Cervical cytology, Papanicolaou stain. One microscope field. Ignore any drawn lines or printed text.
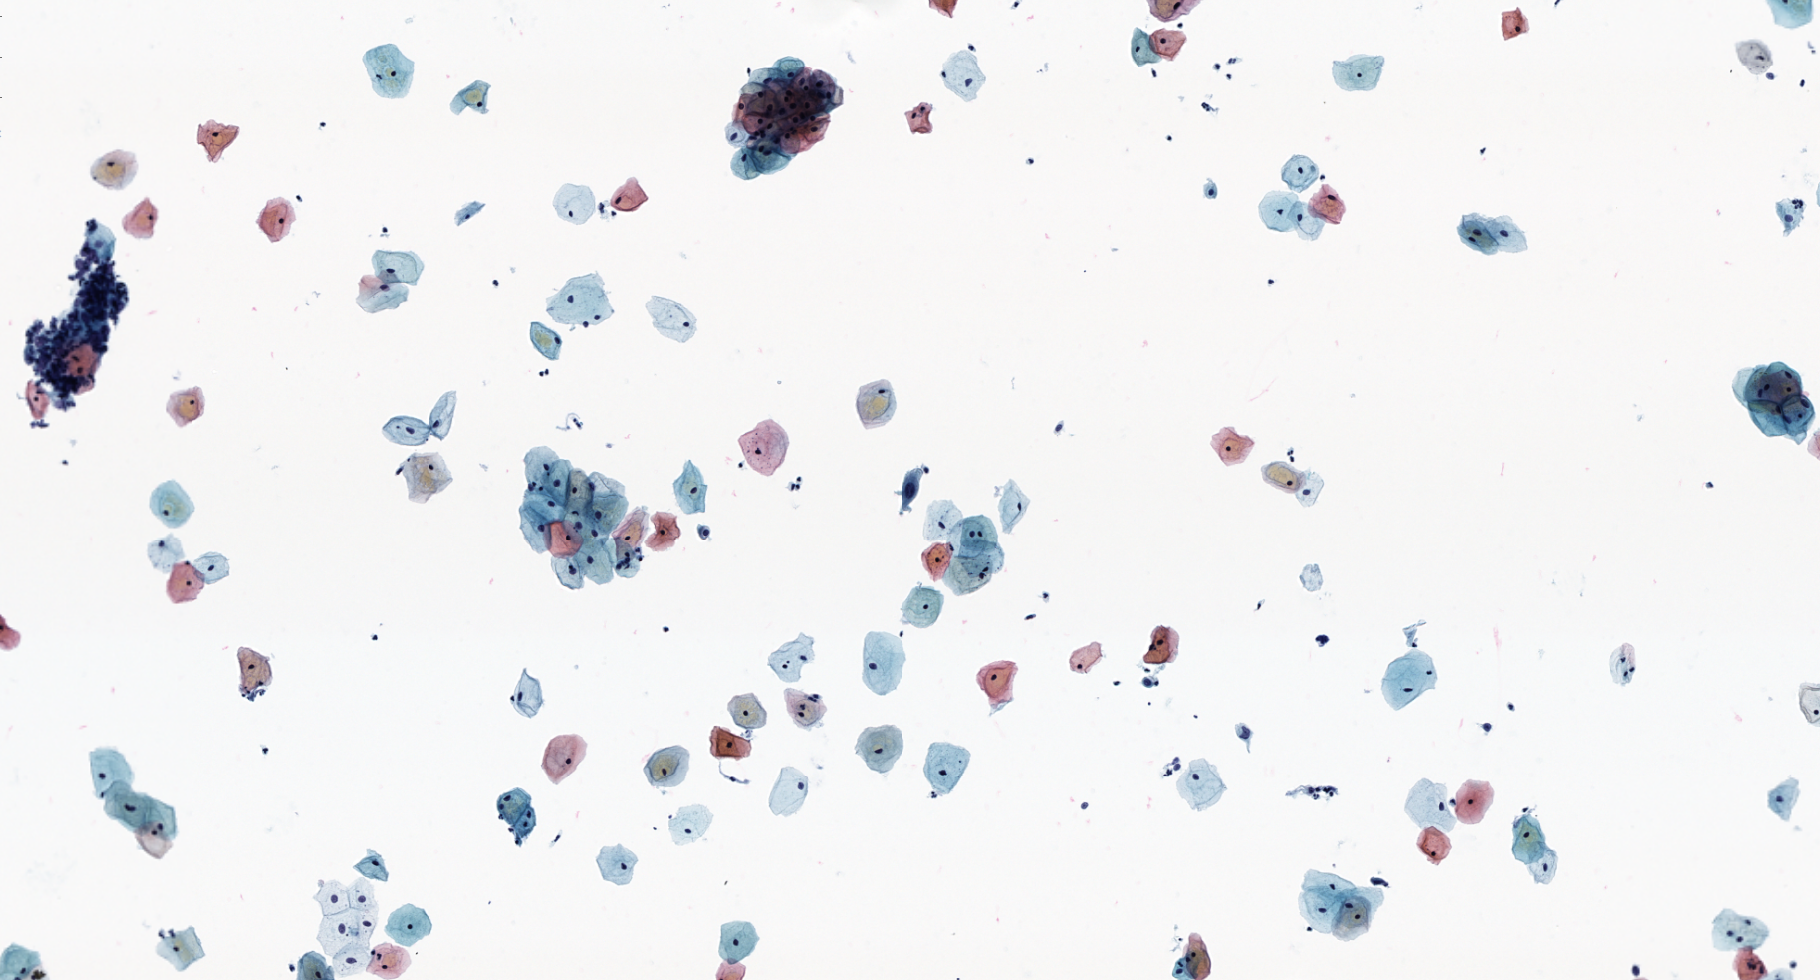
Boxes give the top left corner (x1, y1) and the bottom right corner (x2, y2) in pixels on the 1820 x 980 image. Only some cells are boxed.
1. Superficial squamous cell(s): x1=114, y1=187, x2=170, y2=245
2. Superficial squamous cell(s): x1=155, y1=552, x2=212, y2=621
3. Superficial squamous cell(s): x1=160, y1=373, x2=211, y2=432
4. Superficial squamous cell(s): x1=192, y1=107, x2=240, y2=167
5. Superficial squamous cell(s): x1=252, y1=189, x2=299, y2=250
6. Superficial squamous cell(s): x1=536, y1=720, x2=588, y2=805
7. Superficial squamous cell(s): x1=604, y1=168, x2=656, y2=227
8. Superficial squamous cell(s): x1=699, y1=711, x2=762, y2=780
9. Superficial squamous cell(s): x1=726, y1=408, x2=797, y2=486
10. ASC-H: x1=891, y1=446, x2=938, y2=528
11. Superficial squamous cell(s): x1=909, y1=534, x2=963, y2=588
12. Superficial squamous cell(s): x1=969, y1=650, x2=1021, y2=717
13. Superficial squamous cell(s): x1=1130, y1=612, x2=1198, y2=678
14. Superficial squamous cell(s): x1=1143, y1=21, x2=1200, y2=65
15. Superficial squamous cell(s): x1=1187, y1=420, x2=1266, y2=483
16. Superficial squamous cell(s): x1=1298, y1=174, x2=1352, y2=226
17. Superficial squamous cell(s): x1=1446, y1=764, x2=1494, y2=833